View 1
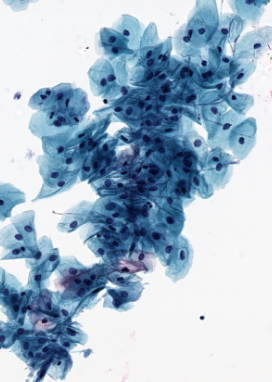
Papanicolaou-stained cervical cytology.
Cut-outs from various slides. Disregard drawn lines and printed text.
Finding: fungal organisms morphologically consistent with Candida spp.
Category: organism
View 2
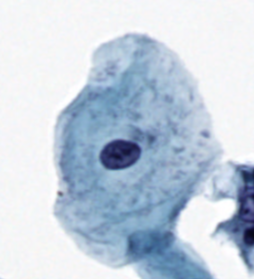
Finding: intermediate squamous cell(s)
Category: normal cellular component